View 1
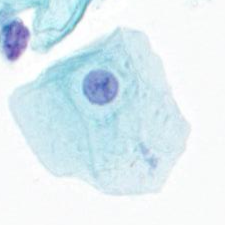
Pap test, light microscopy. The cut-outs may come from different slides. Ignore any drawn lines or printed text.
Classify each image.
This shows intermediate squamous cell(s).
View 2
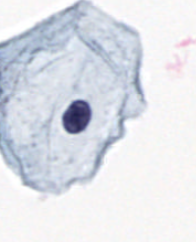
Intermediate squamous cell(s). Category: normal cellular component.
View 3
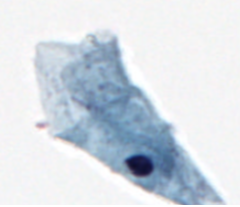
Intermediate squamous cell(s).
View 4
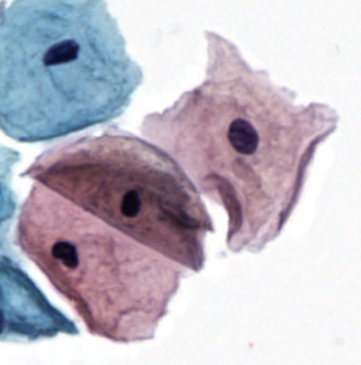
Interpretation: superficial squamous cell(s).
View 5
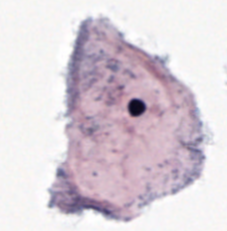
Superficial squamous cell(s). Category: normal cellular component.
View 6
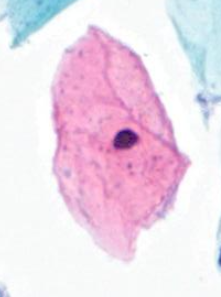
This shows superficial squamous cell(s).
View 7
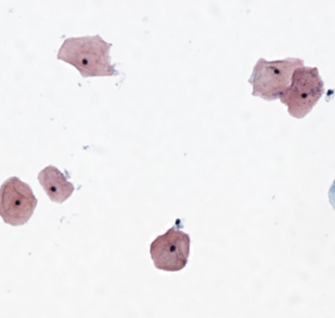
Seen here: superficial squamous cell(s) (category: normal cellular component).
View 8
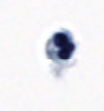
Read as polymorphonuclear neutrophil(s).